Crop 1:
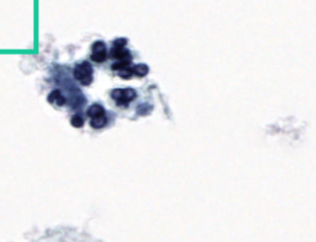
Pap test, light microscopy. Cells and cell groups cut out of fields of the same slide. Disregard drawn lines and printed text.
Finding: polymorphonuclear neutrophil(s)
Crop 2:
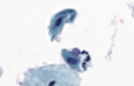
Finding: squamous metaplasia
Category: non-neoplastic finding
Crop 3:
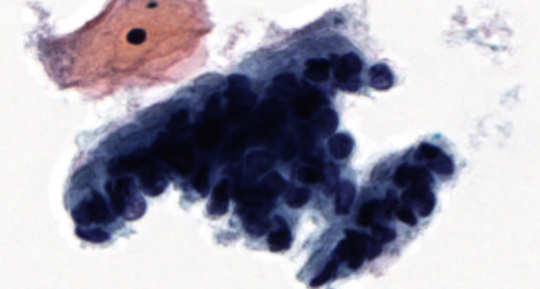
Finding: endocervical glandular cell(s)
Category: normal cellular component
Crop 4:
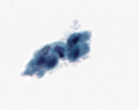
Finding: squamous metaplasia
Category: non-neoplastic finding